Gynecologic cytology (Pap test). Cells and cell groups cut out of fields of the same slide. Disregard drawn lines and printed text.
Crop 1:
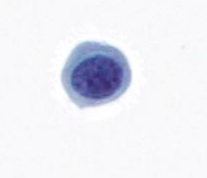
Finding: HSIL
Category: epithelial cell abnormality, squamous
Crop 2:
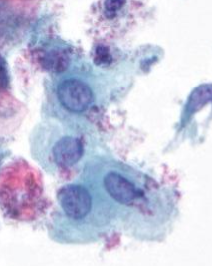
Finding: low-grade squamous intraepithelial lesion (LSIL)
Category: epithelial cell abnormality, squamous
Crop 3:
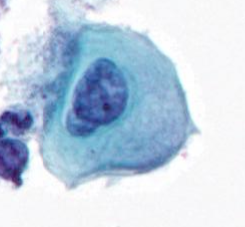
Finding: ASC-H
Category: epithelial cell abnormality, squamous
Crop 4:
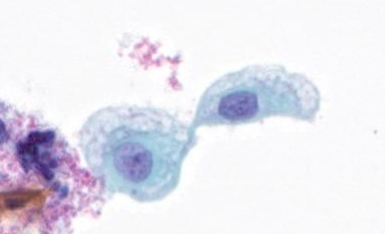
Finding: squamous metaplasia
Category: non-neoplastic finding
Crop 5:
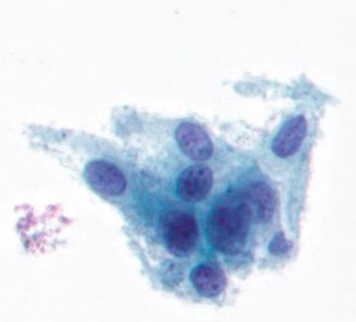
Finding: ASC-H
Category: epithelial cell abnormality, squamous
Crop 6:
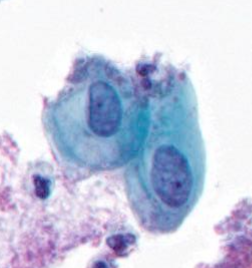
Finding: ASC-H
Category: epithelial cell abnormality, squamous